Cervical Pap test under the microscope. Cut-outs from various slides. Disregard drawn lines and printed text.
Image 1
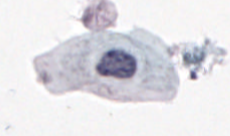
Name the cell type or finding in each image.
Interpretation: intermediate squamous cell(s).
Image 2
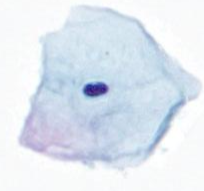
Seen here: superficial squamous cell(s) (category: normal cellular component).
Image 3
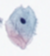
This shows superficial squamous cell(s).
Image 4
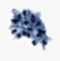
Polymorphonuclear neutrophil(s).
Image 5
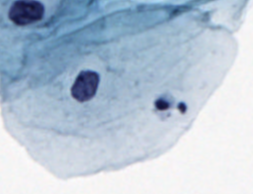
Intermediate squamous cell(s). Category: normal cellular component.